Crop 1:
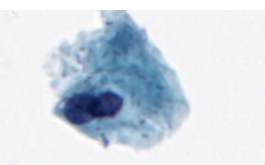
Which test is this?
Pap test, light microscopy.
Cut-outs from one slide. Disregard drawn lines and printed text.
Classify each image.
Read as squamous metaplasia.
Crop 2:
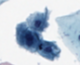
Seen here: squamous metaplasia (category: non-neoplastic finding).
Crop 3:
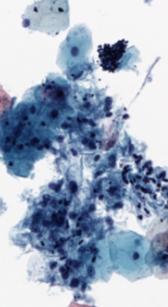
This shows fungal organisms morphologically consistent with Candida spp.
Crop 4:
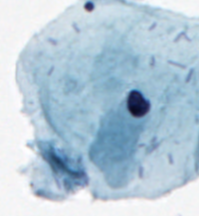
This shows superficial squamous cell(s).
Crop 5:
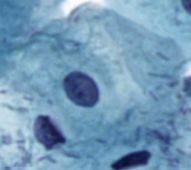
This shows intermediate squamous cell(s).
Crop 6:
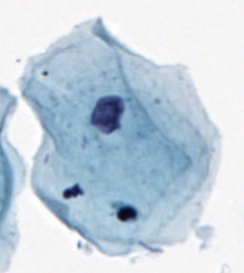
Seen here: intermediate squamous cell(s) (category: normal cellular component).
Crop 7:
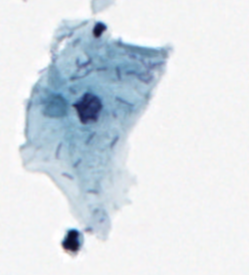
Read as intermediate squamous cell(s).
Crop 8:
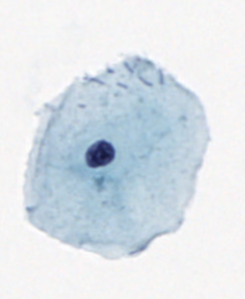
Intermediate squamous cell(s).